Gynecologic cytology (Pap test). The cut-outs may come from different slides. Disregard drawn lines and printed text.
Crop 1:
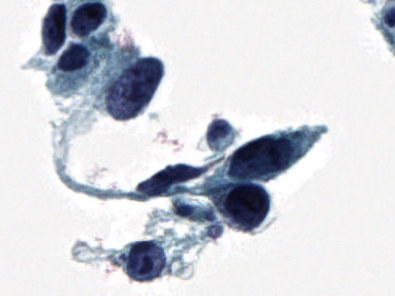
Finding: HSIL
Category: epithelial cell abnormality, squamous
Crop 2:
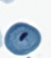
Finding: squamous metaplasia
Category: non-neoplastic finding